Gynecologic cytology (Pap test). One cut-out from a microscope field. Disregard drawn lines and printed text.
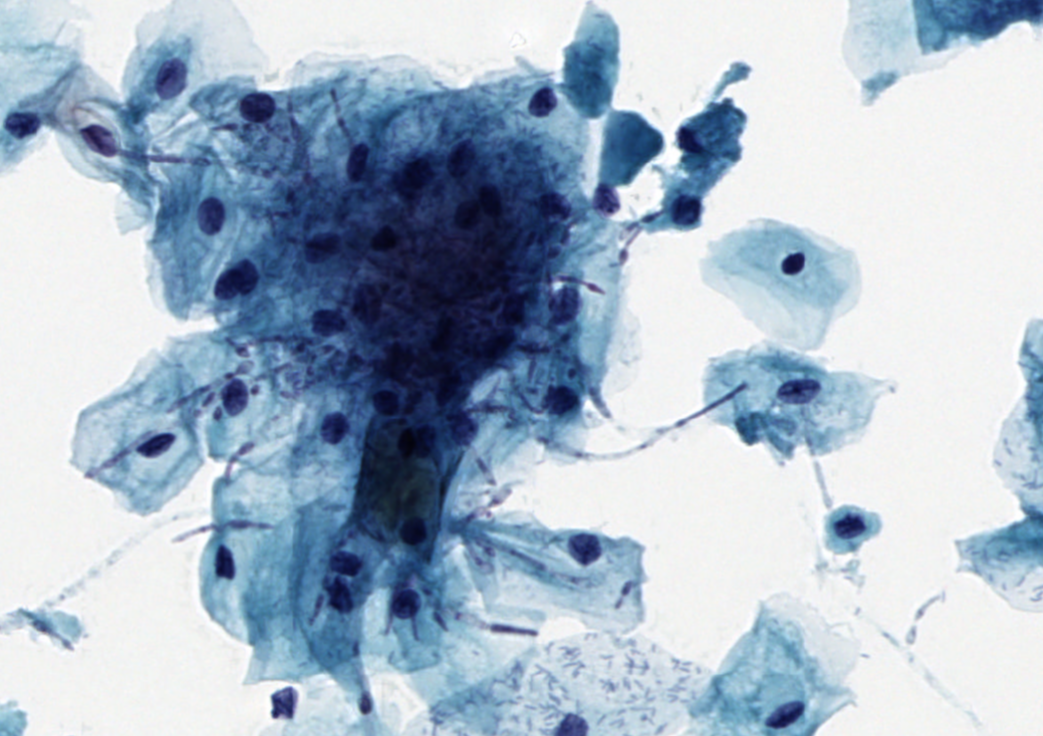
Finding: Candida spp.
Category: organism